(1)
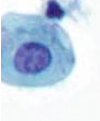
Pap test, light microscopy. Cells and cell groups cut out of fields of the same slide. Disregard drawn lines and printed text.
Finding: squamous metaplasia
Category: non-neoplastic finding
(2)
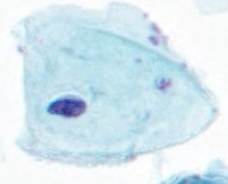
Finding: superficial squamous cell(s)
Category: normal cellular component
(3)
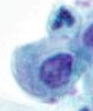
Finding: ASC-H
Category: epithelial cell abnormality, squamous
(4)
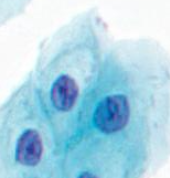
Finding: intermediate squamous cell(s)
Category: normal cellular component
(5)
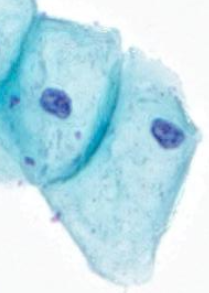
Finding: superficial squamous cell(s)
Category: normal cellular component
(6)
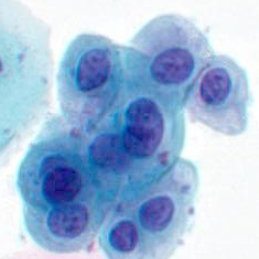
Finding: parabasal cell(s)
Category: normal cellular component